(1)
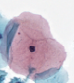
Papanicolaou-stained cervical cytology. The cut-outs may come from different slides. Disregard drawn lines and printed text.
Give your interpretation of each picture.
Interpretation: superficial squamous cell(s).
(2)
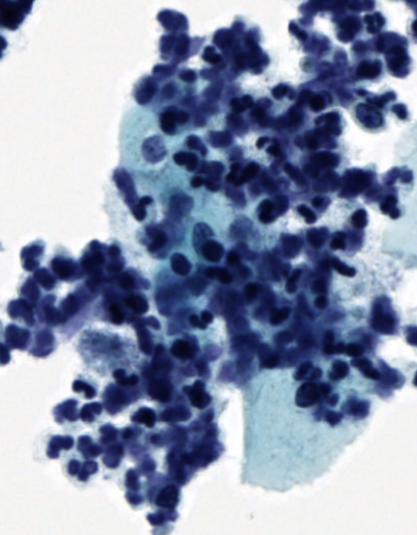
Neutrophil(s).
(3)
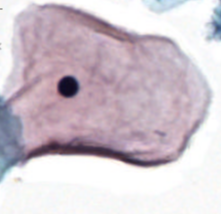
Read as superficial squamous cell(s).
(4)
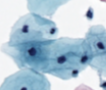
The finding here is intermediate squamous cell(s).